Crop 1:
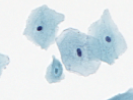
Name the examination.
Gynecologic cytology (Pap test).
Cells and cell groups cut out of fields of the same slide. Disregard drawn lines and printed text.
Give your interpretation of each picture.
Interpretation: superficial squamous cell(s).
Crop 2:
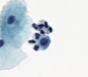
This shows polymorphonuclear neutrophil(s).
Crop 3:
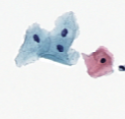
This shows superficial squamous cell(s).
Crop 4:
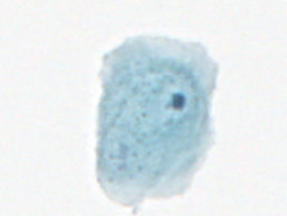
The finding here is superficial squamous cell(s).
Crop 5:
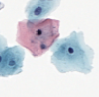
The finding here is superficial squamous cell(s).
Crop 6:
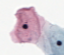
The finding here is superficial squamous cell(s).